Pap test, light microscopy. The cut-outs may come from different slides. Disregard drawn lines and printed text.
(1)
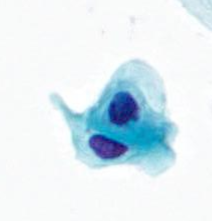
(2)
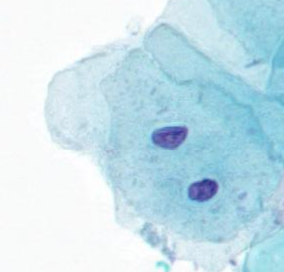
{"image_1": "ASC-US", "image_2": "intermediate squamous cell(s)"}